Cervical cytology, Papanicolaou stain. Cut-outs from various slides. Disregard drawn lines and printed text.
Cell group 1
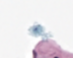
Finding: Trichomonas vaginalis
Category: organism
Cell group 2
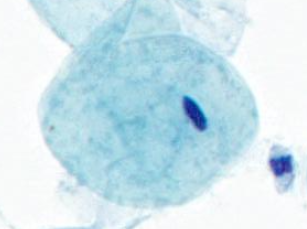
Finding: superficial squamous cell(s)
Category: normal cellular component
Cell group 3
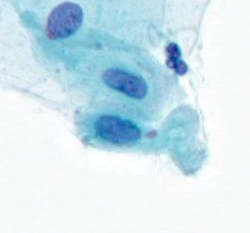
Finding: squamous metaplasia
Category: non-neoplastic finding
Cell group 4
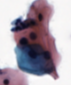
Finding: superficial squamous cell(s)
Category: normal cellular component
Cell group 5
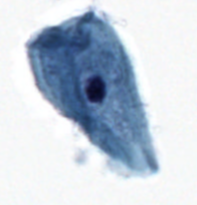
Finding: superficial squamous cell(s)
Category: normal cellular component
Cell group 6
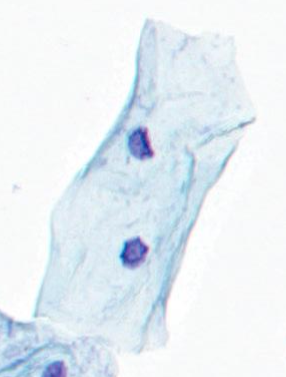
Finding: atypical squamous cells of undetermined significance (ASC-US)
Category: epithelial cell abnormality, squamous